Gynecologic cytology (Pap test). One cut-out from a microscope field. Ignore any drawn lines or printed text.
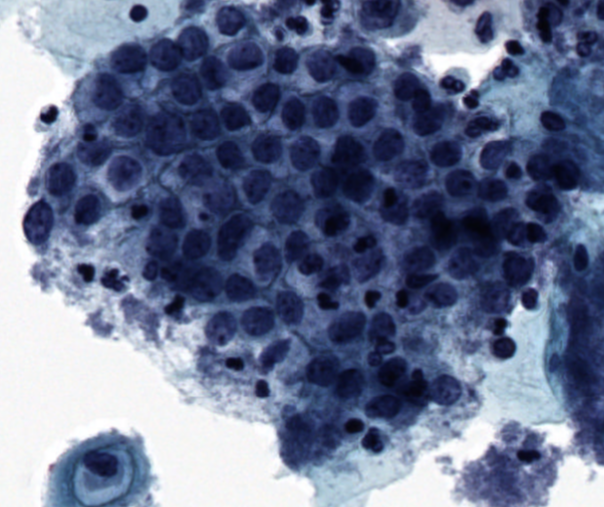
The finding here is endometrial cells.